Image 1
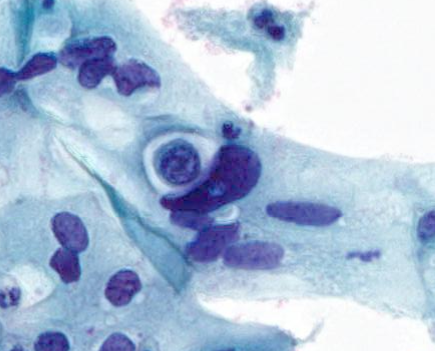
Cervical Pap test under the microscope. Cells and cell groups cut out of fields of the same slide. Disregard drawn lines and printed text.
Finding: squamous cell carcinoma
Category: epithelial cell abnormality, squamous
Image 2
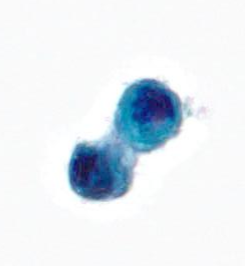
Finding: HSIL
Category: epithelial cell abnormality, squamous
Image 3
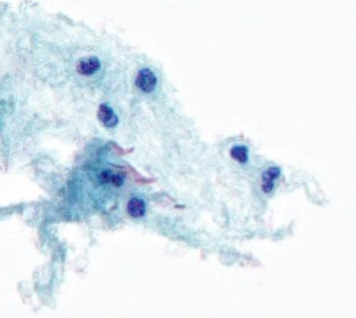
Finding: polymorphonuclear neutrophil(s)
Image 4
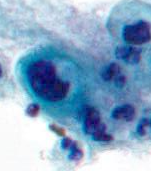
Finding: squamous cell carcinoma
Category: epithelial cell abnormality, squamous